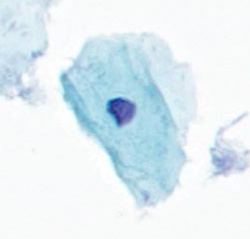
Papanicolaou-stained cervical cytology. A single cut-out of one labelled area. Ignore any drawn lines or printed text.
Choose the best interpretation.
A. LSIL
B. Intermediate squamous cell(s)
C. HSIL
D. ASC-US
B. Intermediate squamous cell(s)